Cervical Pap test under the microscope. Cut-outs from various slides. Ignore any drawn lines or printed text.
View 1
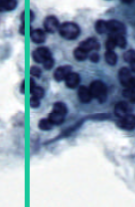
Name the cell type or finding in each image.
Polymorphonuclear neutrophil(s).
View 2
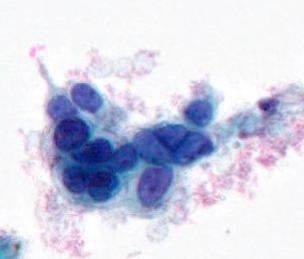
This shows high-grade squamous intraepithelial lesion (HSIL).
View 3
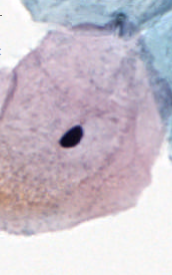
Seen here: superficial squamous cell(s) (category: normal cellular component).